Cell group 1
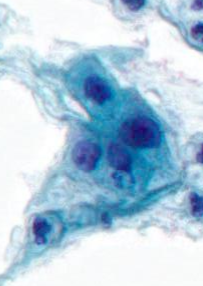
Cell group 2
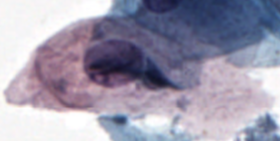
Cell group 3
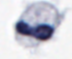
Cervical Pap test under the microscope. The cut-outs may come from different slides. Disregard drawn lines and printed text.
Cell group 1: low-grade squamous intraepithelial lesion (LSIL)
Cell group 2: ASC-US
Cell group 3: polymorphonuclear neutrophil(s)